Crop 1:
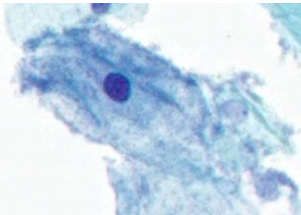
Pap test, light microscopy.
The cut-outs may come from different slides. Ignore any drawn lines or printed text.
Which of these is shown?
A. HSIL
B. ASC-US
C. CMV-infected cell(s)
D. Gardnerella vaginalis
D. Gardnerella vaginalis
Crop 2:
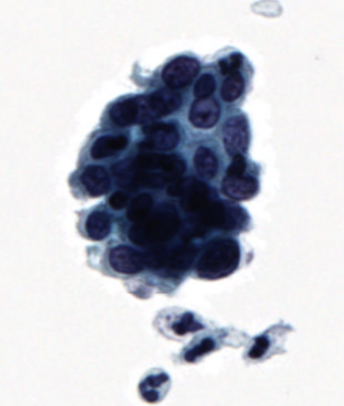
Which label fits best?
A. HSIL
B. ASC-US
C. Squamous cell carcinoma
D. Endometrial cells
A. HSIL
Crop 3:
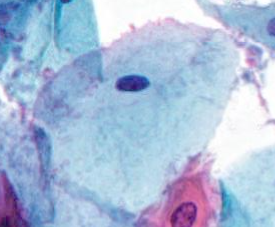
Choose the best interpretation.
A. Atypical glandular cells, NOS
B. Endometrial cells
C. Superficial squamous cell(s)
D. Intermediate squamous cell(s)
C. Superficial squamous cell(s)